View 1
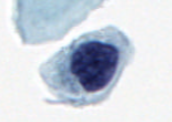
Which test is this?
Cervical Pap test under the microscope.
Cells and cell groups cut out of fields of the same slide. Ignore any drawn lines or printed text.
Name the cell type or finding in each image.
Atypical squamous cells, cannot exclude HSIL (ASC-H). Category: epithelial cell abnormality, squamous.
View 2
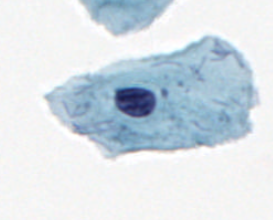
Intermediate squamous cell(s).
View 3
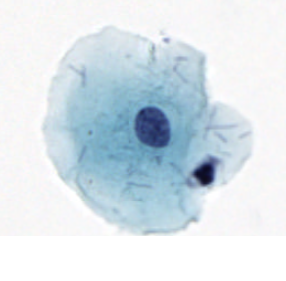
Intermediate squamous cell(s).
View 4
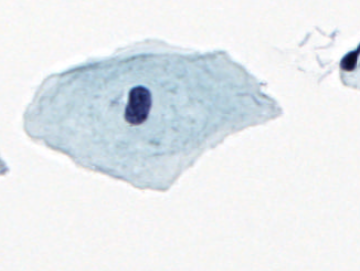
This shows intermediate squamous cell(s).
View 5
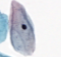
Interpretation: superficial squamous cell(s).
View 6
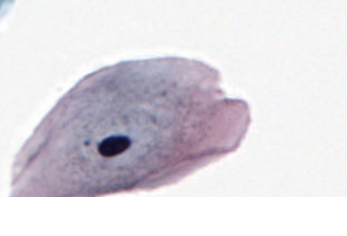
Superficial squamous cell(s).